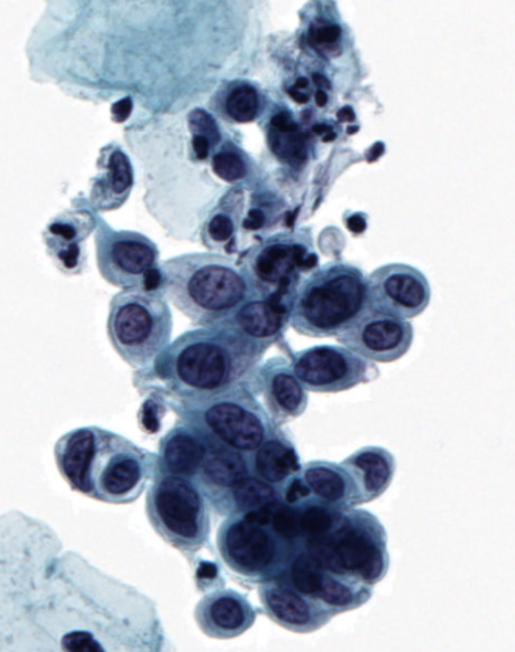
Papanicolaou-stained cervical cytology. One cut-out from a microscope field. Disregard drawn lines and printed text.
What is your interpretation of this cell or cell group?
The finding here is HSIL.